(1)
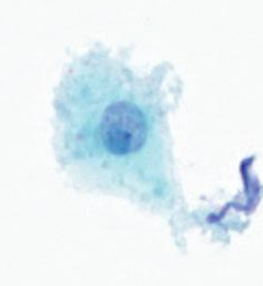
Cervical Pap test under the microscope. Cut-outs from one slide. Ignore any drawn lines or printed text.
Finding: parabasal cell(s)
Category: normal cellular component
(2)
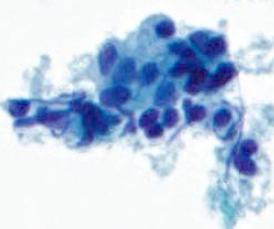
Finding: parabasal cell(s)
Category: normal cellular component
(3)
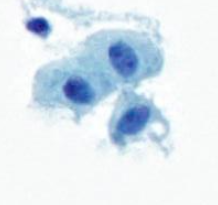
Finding: parabasal cell(s)
Category: normal cellular component